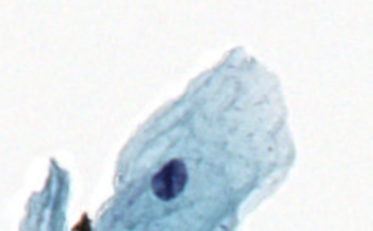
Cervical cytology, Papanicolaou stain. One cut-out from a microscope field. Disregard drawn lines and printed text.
This shows intermediate squamous cell(s).